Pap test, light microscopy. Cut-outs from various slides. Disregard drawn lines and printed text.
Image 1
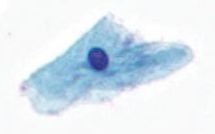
Read as superficial squamous cell(s).
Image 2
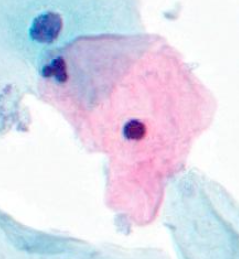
This shows superficial squamous cell(s).
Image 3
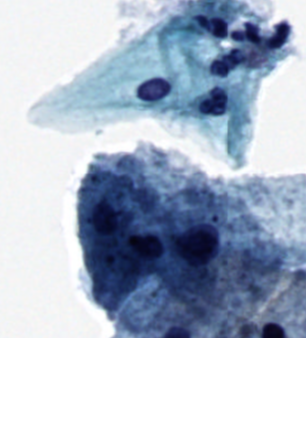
Interpretation: Gardnerella vaginalis (shift in flora suggestive of bacterial vaginosis).
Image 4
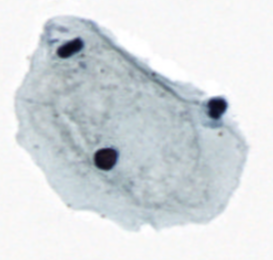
The finding here is superficial squamous cell(s).
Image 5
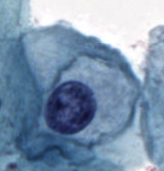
Interpretation: ASC-US.